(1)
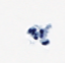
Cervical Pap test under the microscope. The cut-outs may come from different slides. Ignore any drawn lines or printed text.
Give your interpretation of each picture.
The finding here is polymorphonuclear neutrophil(s).
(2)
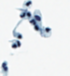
The finding here is polymorphonuclear neutrophil(s).
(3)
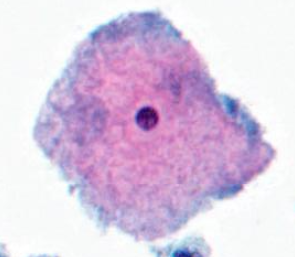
Interpretation: shift in flora suggestive of bacterial vaginosis.
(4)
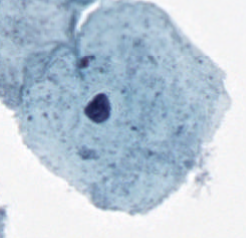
Superficial squamous cell(s).